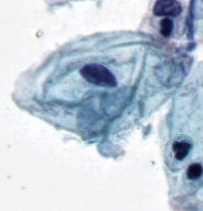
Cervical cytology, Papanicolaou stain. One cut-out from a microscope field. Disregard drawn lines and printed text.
Intermediate squamous cell(s). Category: normal cellular component.